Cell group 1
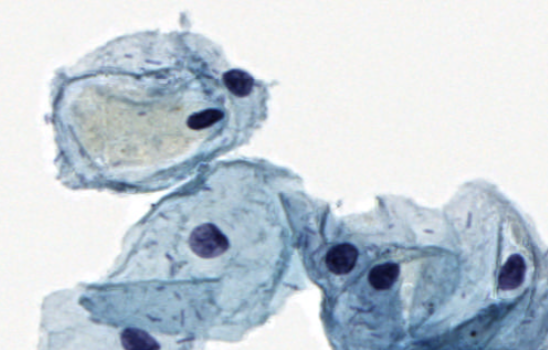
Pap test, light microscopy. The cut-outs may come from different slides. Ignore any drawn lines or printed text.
Finding: intermediate squamous cell(s)
Category: normal cellular component
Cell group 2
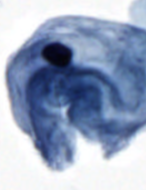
Finding: superficial squamous cell(s)
Category: normal cellular component
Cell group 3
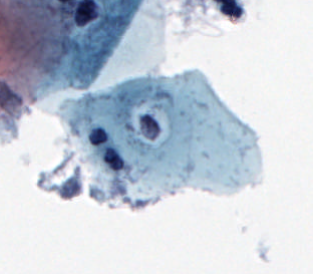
Finding: squamous cell(s) with a perinuclear halo
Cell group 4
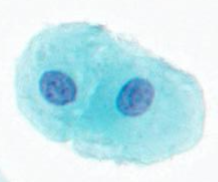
Finding: squamous metaplasia
Category: non-neoplastic finding
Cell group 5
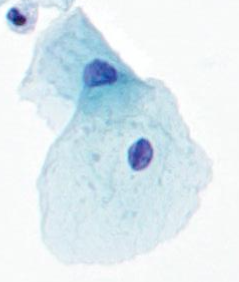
Finding: intermediate squamous cell(s)
Category: normal cellular component
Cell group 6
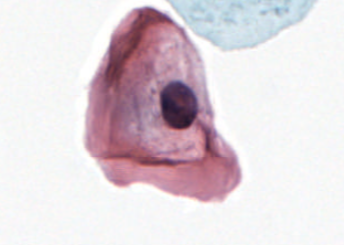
Finding: atypical squamous cells of undetermined significance (ASC-US)
Category: epithelial cell abnormality, squamous